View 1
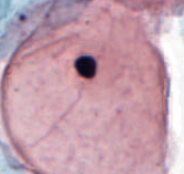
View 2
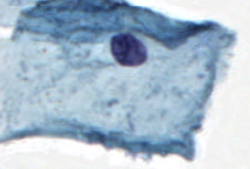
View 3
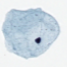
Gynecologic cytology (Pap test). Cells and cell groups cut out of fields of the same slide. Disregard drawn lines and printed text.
View 1: superficial squamous cell(s)
View 2: intermediate squamous cell(s)
View 3: superficial squamous cell(s)